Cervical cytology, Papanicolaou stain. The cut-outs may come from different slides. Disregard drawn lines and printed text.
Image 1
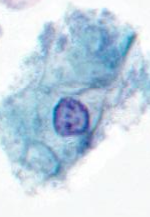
Finding: ASC-US
Category: epithelial cell abnormality, squamous
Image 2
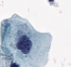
Finding: ASC-US
Category: epithelial cell abnormality, squamous
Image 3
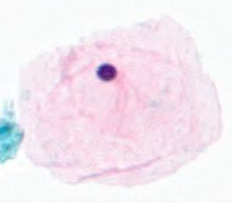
Finding: superficial squamous cell(s)
Category: normal cellular component
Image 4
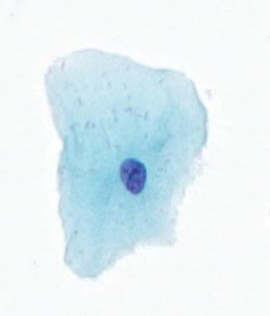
Finding: intermediate squamous cell(s)
Category: normal cellular component
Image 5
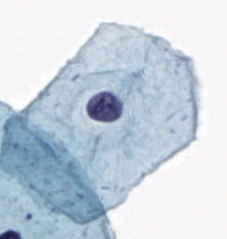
Finding: intermediate squamous cell(s)
Category: normal cellular component
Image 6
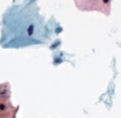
Finding: Trichomonas vaginalis
Category: organism